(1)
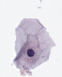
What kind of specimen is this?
Gynecologic cytology (Pap test).
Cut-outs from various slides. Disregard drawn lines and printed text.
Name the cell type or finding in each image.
Read as superficial squamous cell(s).
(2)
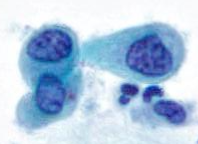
Interpretation: HSIL.
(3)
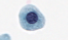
This shows squamous metaplasia.
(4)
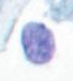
Read as lymphocyte(s).
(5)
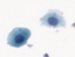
Squamous metaplasia. Category: non-neoplastic finding.